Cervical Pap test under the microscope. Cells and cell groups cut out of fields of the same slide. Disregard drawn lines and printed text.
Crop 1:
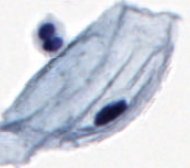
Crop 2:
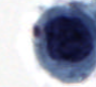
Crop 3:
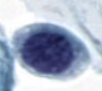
Crop 1: superficial squamous cell(s)
Crop 2: high-grade squamous intraepithelial lesion (HSIL)
Crop 3: parabasal cell(s)